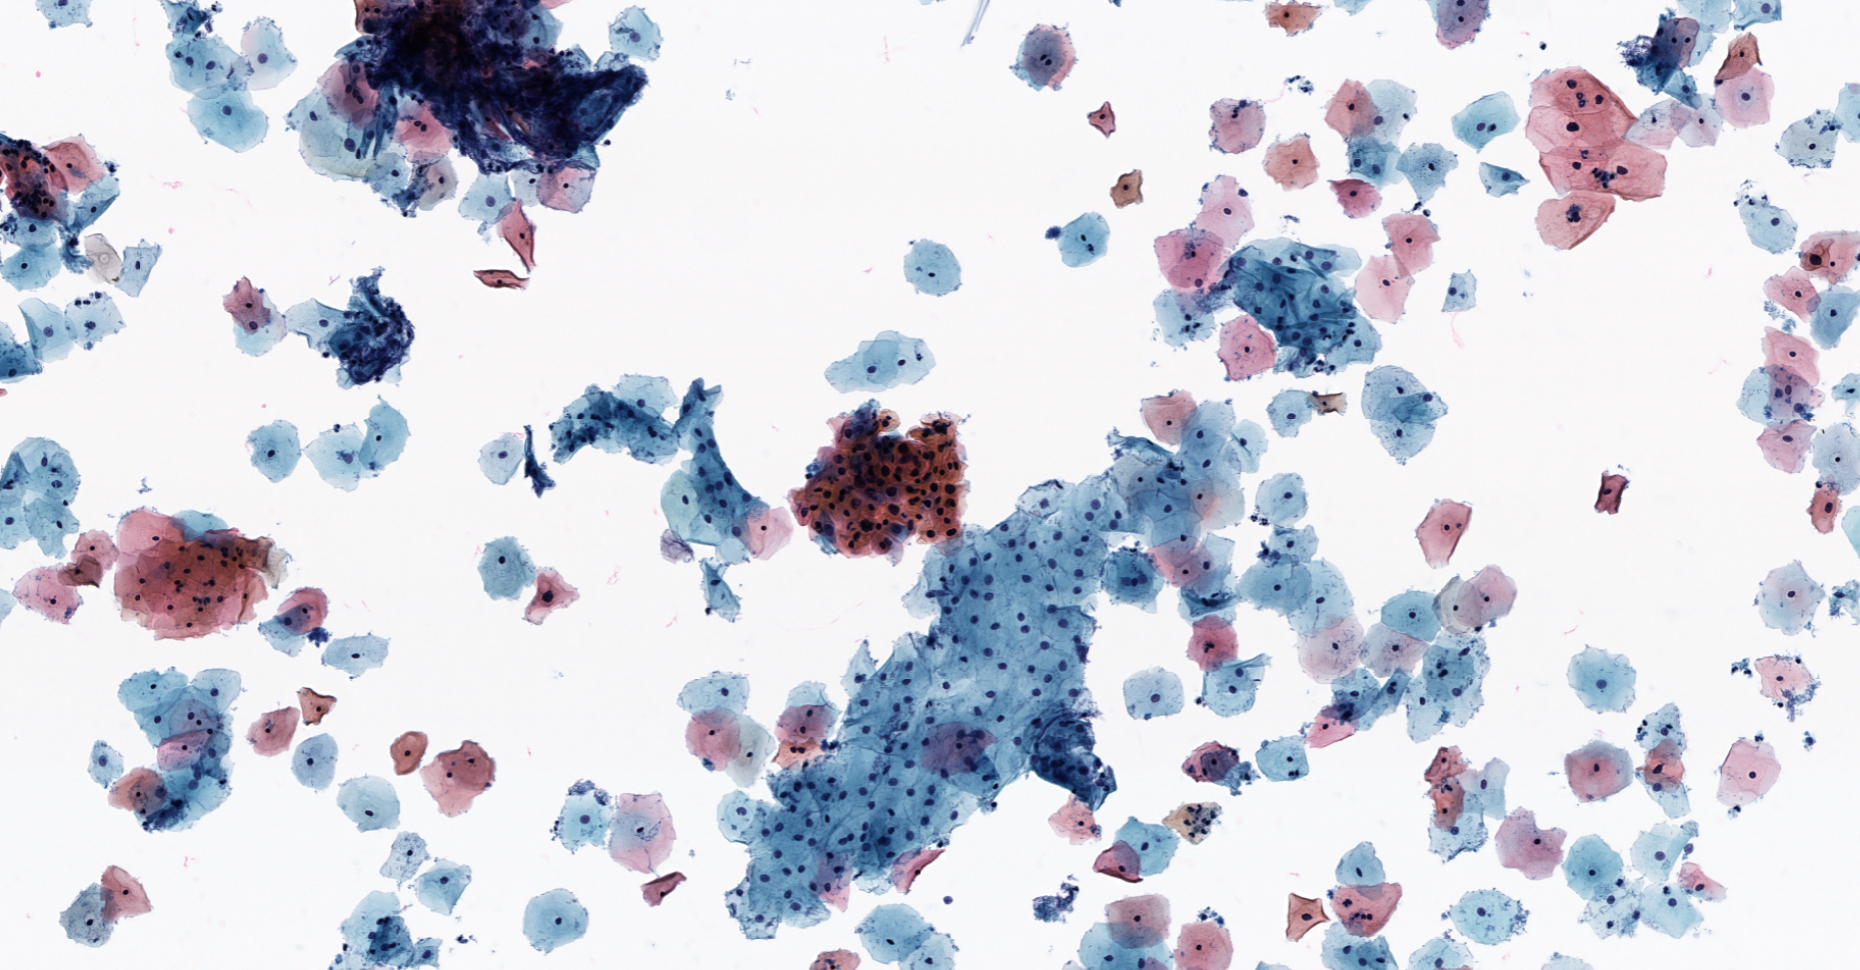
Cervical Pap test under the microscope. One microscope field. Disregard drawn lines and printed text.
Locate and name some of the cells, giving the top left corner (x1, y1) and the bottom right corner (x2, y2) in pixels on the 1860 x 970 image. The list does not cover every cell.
Low-grade squamous intraepithelial lesion (LSIL) at x1=771, y1=403, x2=981, y2=574